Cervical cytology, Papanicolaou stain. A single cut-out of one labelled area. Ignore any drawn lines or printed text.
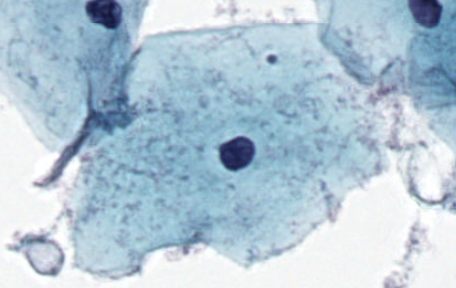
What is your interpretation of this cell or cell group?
Interpretation: intermediate squamous cell(s).